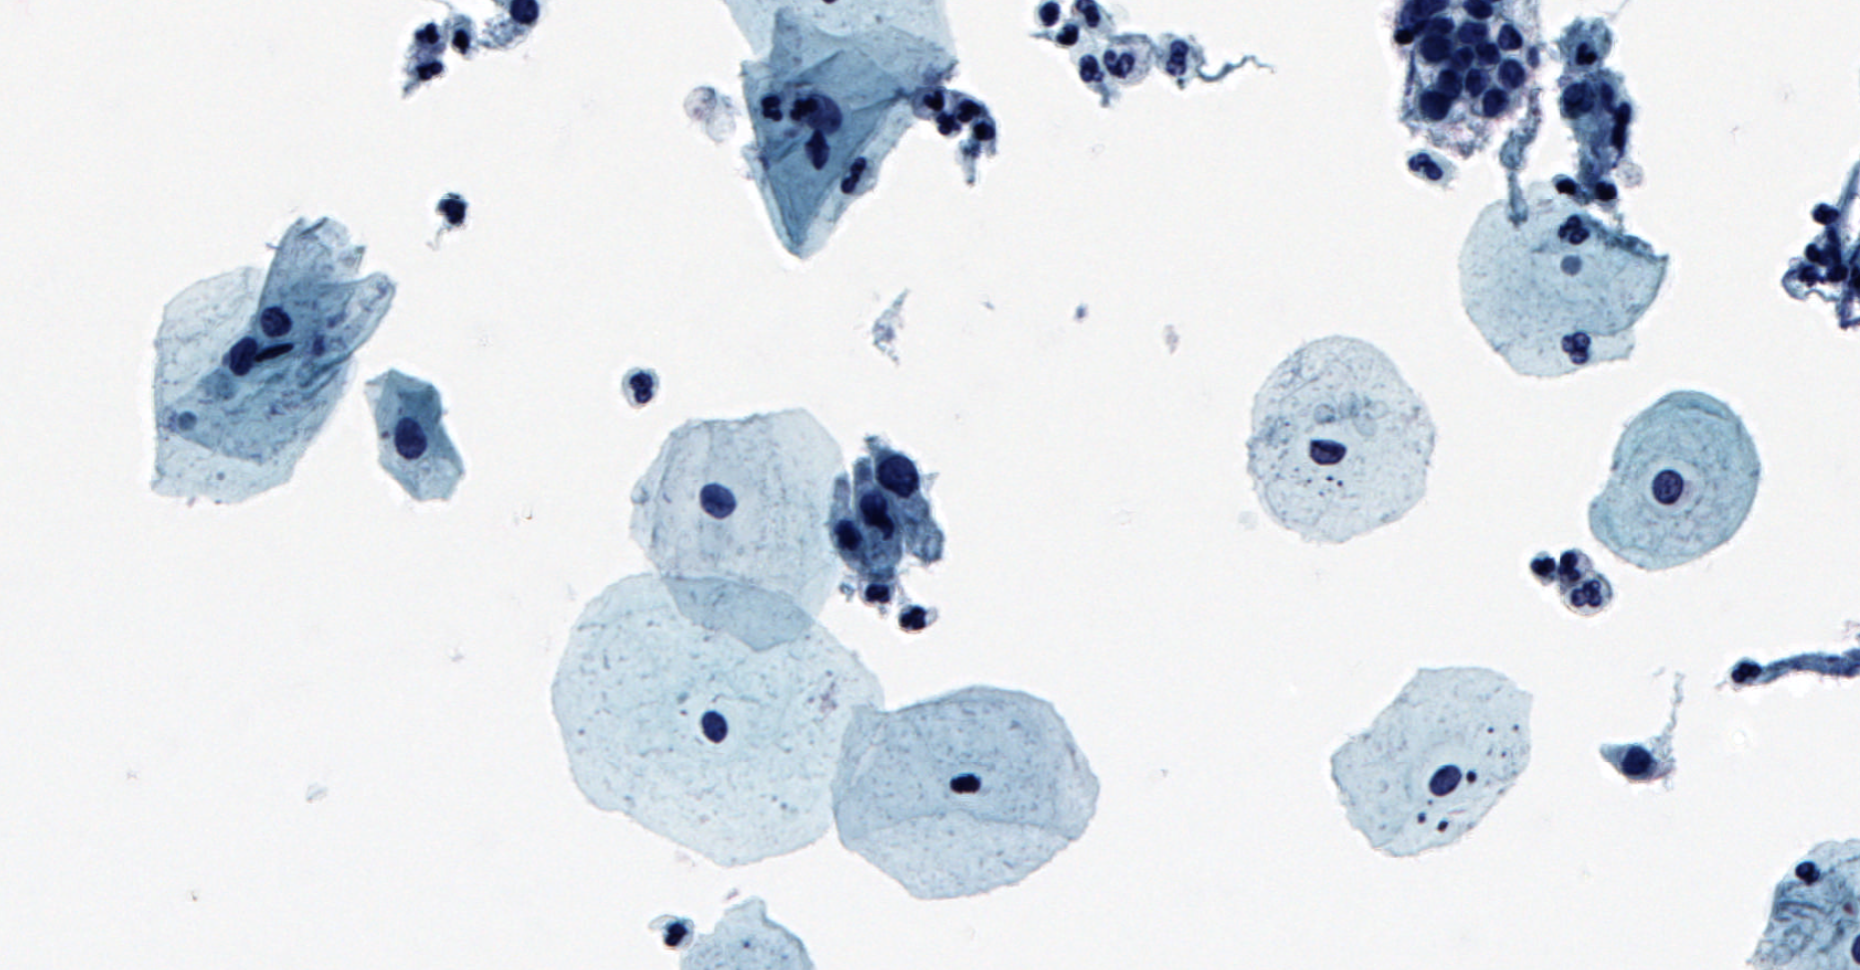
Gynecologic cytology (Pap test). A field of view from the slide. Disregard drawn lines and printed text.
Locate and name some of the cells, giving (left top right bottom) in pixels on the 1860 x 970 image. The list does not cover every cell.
1. Intermediate squamous cell(s): (162 233 531 558)
2. Polymorphonuclear neutrophil(s): (605 353 695 469)
3. Intermediate squamous cell(s): (680 0 1014 285)
4. Endocervical glandular cell(s): (760 399 1075 643)
5. Superficial squamous cell(s): (828 676 1149 895)
6. Polymorphonuclear neutrophil(s): (1027 3 1248 141)
7. Intermediate squamous cell(s): (1292 659 1639 917)
8. Intermediate squamous cell(s): (1436 150 1764 364)
9. Intermediate squamous cell(s): (1584 362 1803 611)